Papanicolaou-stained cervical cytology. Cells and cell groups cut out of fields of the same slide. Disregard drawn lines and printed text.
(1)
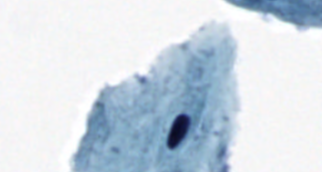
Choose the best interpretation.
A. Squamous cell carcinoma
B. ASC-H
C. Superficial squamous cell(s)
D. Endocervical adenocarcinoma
C. Superficial squamous cell(s)
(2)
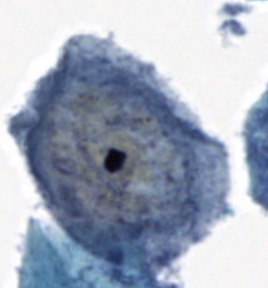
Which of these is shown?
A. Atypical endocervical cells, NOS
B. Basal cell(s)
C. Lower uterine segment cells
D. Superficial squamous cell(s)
D. Superficial squamous cell(s)
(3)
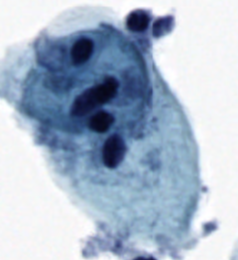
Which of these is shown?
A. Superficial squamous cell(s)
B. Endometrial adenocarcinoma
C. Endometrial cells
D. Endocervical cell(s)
A. Superficial squamous cell(s)